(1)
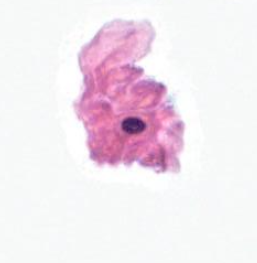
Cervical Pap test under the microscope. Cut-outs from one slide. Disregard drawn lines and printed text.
Finding: superficial squamous cell(s)
Category: normal cellular component
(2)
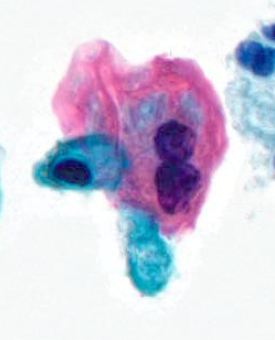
Finding: low-grade squamous intraepithelial lesion (LSIL)
Category: epithelial cell abnormality, squamous
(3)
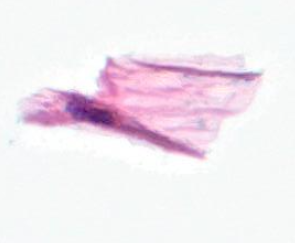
Finding: superficial squamous cell(s)
Category: normal cellular component
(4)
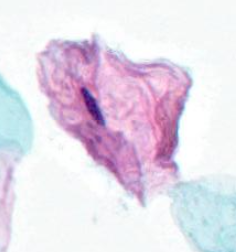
Finding: superficial squamous cell(s)
Category: normal cellular component
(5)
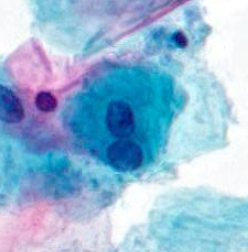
Finding: low-grade squamous intraepithelial lesion (LSIL)
Category: epithelial cell abnormality, squamous